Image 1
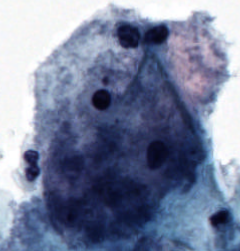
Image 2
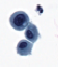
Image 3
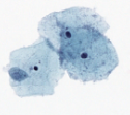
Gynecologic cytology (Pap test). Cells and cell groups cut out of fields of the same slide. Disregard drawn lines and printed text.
Image 1: Gardnerella vaginalis (shift in flora suggestive of bacterial vaginosis)
Image 2: HSIL
Image 3: superficial squamous cell(s)